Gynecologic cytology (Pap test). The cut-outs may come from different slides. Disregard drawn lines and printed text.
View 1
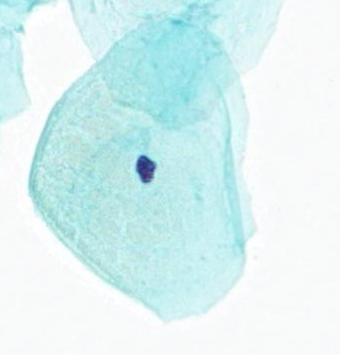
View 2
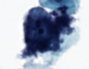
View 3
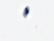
{"view_1": "superficial squamous cell(s)", "view_2": "Gardnerella vaginalis", "view_3": "neutrophil(s)"}